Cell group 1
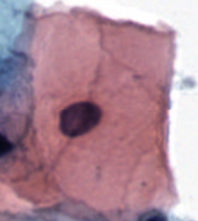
Cervical cytology, Papanicolaou stain.
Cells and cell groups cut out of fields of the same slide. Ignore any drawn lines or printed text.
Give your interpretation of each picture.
The finding here is superficial squamous cell(s).
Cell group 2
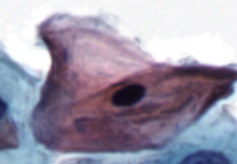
Seen here: superficial squamous cell(s) (category: normal cellular component).
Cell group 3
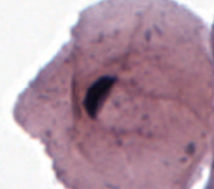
Superficial squamous cell(s). Category: normal cellular component.
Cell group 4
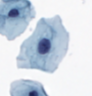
Intermediate squamous cell(s). Category: normal cellular component.
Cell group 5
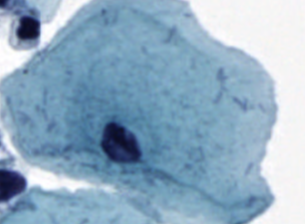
Seen here: superficial squamous cell(s) (category: normal cellular component).
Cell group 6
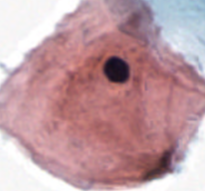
Interpretation: superficial squamous cell(s).